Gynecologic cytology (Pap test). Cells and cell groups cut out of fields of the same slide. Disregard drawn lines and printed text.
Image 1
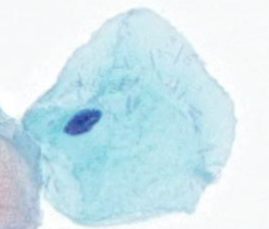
Seen here: intermediate squamous cell(s) (category: normal cellular component).
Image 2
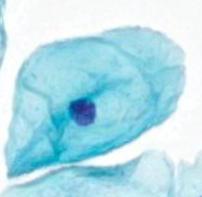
Intermediate squamous cell(s).